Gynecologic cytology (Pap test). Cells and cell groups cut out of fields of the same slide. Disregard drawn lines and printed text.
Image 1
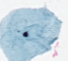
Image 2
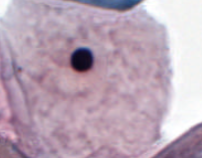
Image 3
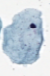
{"image_1": "superficial squamous cell(s)", "image_2": "superficial squamous cell(s)", "image_3": "superficial squamous cell(s)"}